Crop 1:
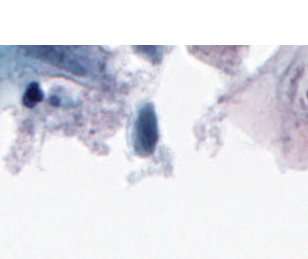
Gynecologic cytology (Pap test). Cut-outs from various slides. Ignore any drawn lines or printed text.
Finding: Trichomonas vaginalis
Category: organism
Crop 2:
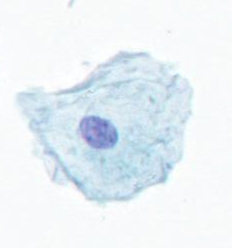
Finding: intermediate squamous cell(s)
Category: normal cellular component
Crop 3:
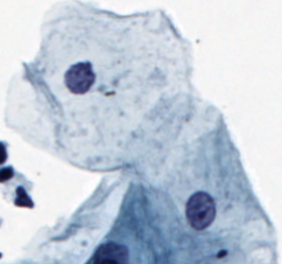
Finding: intermediate squamous cell(s)
Category: normal cellular component
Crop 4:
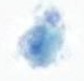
Finding: Trichomonas vaginalis
Category: organism
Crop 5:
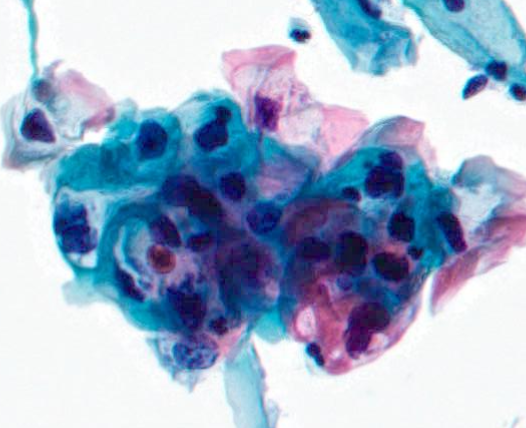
Finding: low-grade squamous intraepithelial lesion (LSIL)
Category: epithelial cell abnormality, squamous
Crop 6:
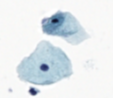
Finding: superficial squamous cell(s)
Category: normal cellular component
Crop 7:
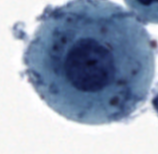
Finding: parabasal cell(s)
Category: normal cellular component
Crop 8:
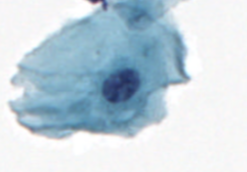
Finding: intermediate squamous cell(s)
Category: normal cellular component